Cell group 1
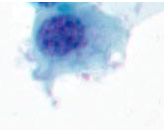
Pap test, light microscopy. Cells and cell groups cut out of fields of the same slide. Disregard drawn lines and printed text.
This shows atypical squamous cells of undetermined significance (ASC-US).
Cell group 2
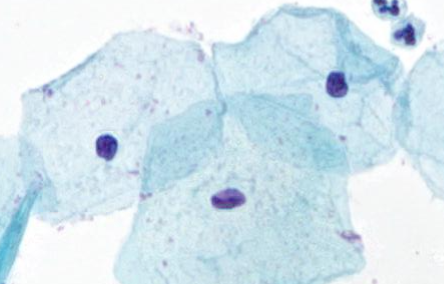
Read as intermediate squamous cell(s).
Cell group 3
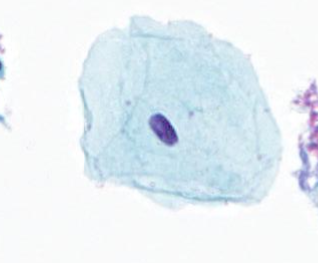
Read as intermediate squamous cell(s).